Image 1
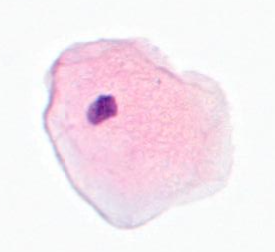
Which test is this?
Cervical cytology, Papanicolaou stain.
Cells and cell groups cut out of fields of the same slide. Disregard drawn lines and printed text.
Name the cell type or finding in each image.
Seen here: keratotic change (category: non-neoplastic finding).
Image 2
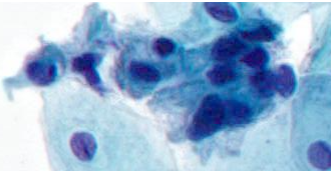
Read as endocervical cell(s).
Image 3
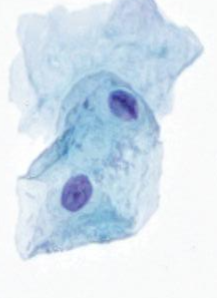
Intermediate squamous cell(s).
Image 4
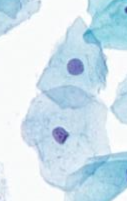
Intermediate squamous cell(s).
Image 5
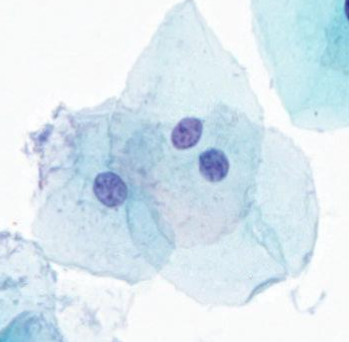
Intermediate squamous cell(s). Category: normal cellular component.
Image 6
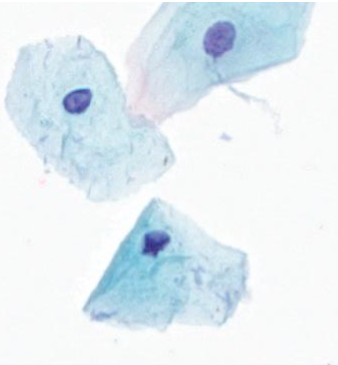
Read as intermediate squamous cell(s).